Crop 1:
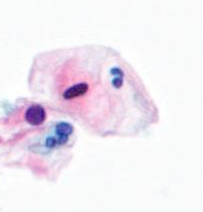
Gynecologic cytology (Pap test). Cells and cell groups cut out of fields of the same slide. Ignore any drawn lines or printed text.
{"finding": "superficial squamous cell(s)", "category": "normal cellular component"}
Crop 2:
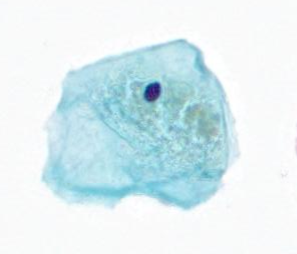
{"finding": "superficial squamous cell(s)", "category": "normal cellular component"}
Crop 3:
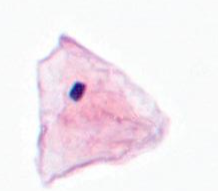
{"finding": "superficial squamous cell(s)", "category": "normal cellular component"}
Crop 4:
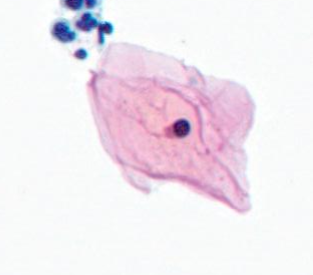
{"finding": "superficial squamous cell(s)", "category": "normal cellular component"}
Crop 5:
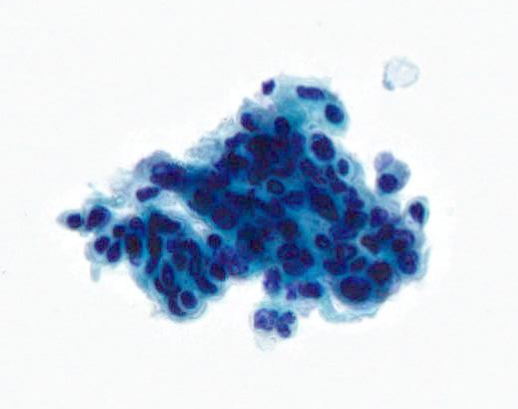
{"finding": "HSIL", "category": "epithelial cell abnormality, squamous"}